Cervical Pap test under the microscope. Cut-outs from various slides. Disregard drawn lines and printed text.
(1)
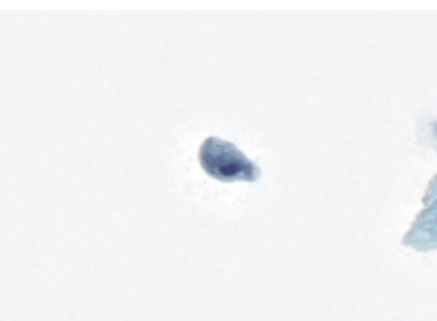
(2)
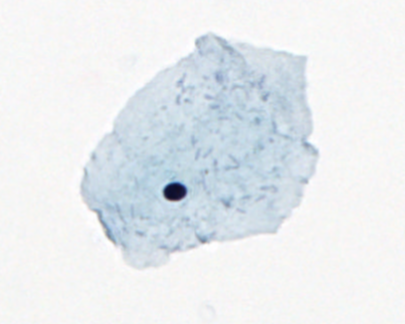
Image 1: Trichomonas vaginalis
Image 2: superficial squamous cell(s)